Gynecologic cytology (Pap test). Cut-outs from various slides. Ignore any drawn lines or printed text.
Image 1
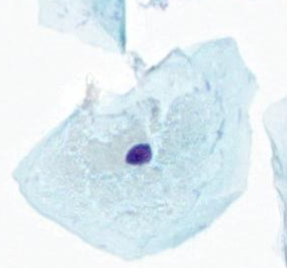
ASC-US.
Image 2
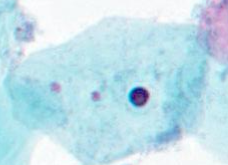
Superficial squamous cell(s).
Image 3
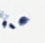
Read as Trichomonas vaginalis.